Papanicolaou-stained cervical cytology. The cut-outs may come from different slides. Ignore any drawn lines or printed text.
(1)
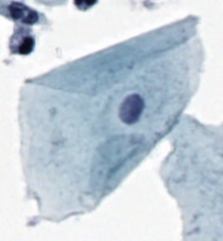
Intermediate squamous cell(s). Category: normal cellular component.
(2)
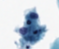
The finding here is squamous metaplasia.
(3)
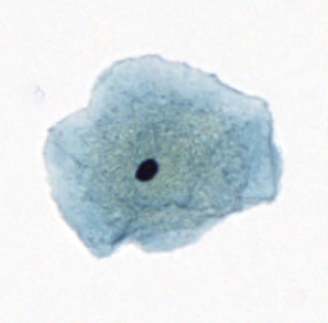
Superficial squamous cell(s). Category: normal cellular component.